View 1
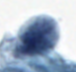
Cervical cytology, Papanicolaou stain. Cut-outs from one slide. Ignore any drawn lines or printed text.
{"finding": "Trichomonas vaginalis", "category": "organism"}
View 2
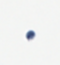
{"finding": "Trichomonas vaginalis", "category": "organism"}
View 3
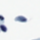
{"finding": "Trichomonas vaginalis", "category": "organism"}